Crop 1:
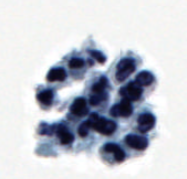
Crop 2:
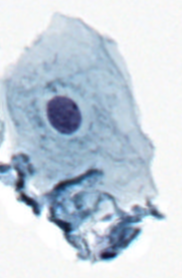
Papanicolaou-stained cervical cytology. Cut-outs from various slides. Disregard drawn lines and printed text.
Crop 1: neutrophil(s)
Crop 2: intermediate squamous cell(s)